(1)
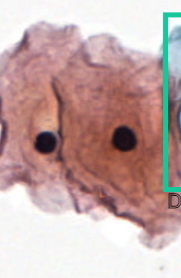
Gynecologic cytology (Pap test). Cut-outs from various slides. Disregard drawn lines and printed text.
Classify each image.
The finding here is superficial squamous cell(s).
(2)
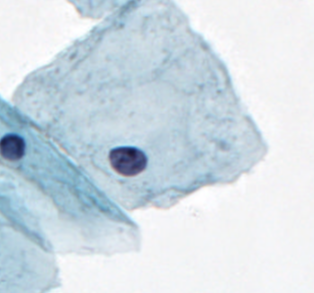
Intermediate squamous cell(s). Category: normal cellular component.
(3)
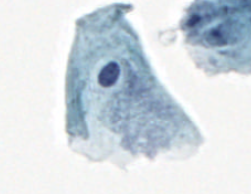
Superficial squamous cell(s). Category: normal cellular component.
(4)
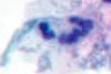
Interpretation: polymorphonuclear neutrophil(s).